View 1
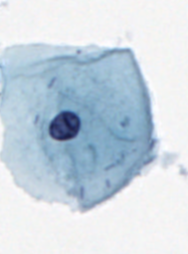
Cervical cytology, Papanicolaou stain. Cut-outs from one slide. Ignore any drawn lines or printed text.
Interpretation: intermediate squamous cell(s).
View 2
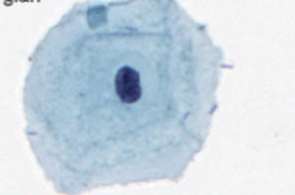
The finding here is intermediate squamous cell(s).